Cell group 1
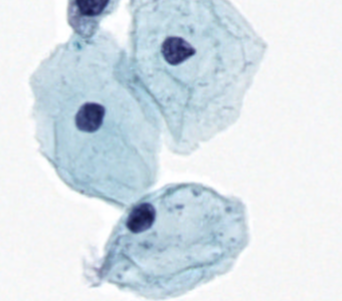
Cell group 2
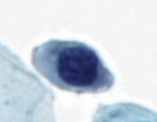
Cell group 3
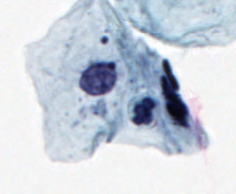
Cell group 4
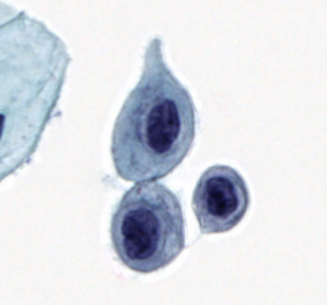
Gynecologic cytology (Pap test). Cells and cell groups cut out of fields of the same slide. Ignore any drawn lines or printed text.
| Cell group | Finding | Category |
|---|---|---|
| 1 | intermediate squamous cell(s) | normal cellular component |
| 2 | atypical squamous cells, cannot exclude HSIL (ASC-H) | epithelial cell abnormality, squamous |
| 3 | intermediate squamous cell(s) | normal cellular component |
| 4 | squamous metaplasia | non-neoplastic finding |